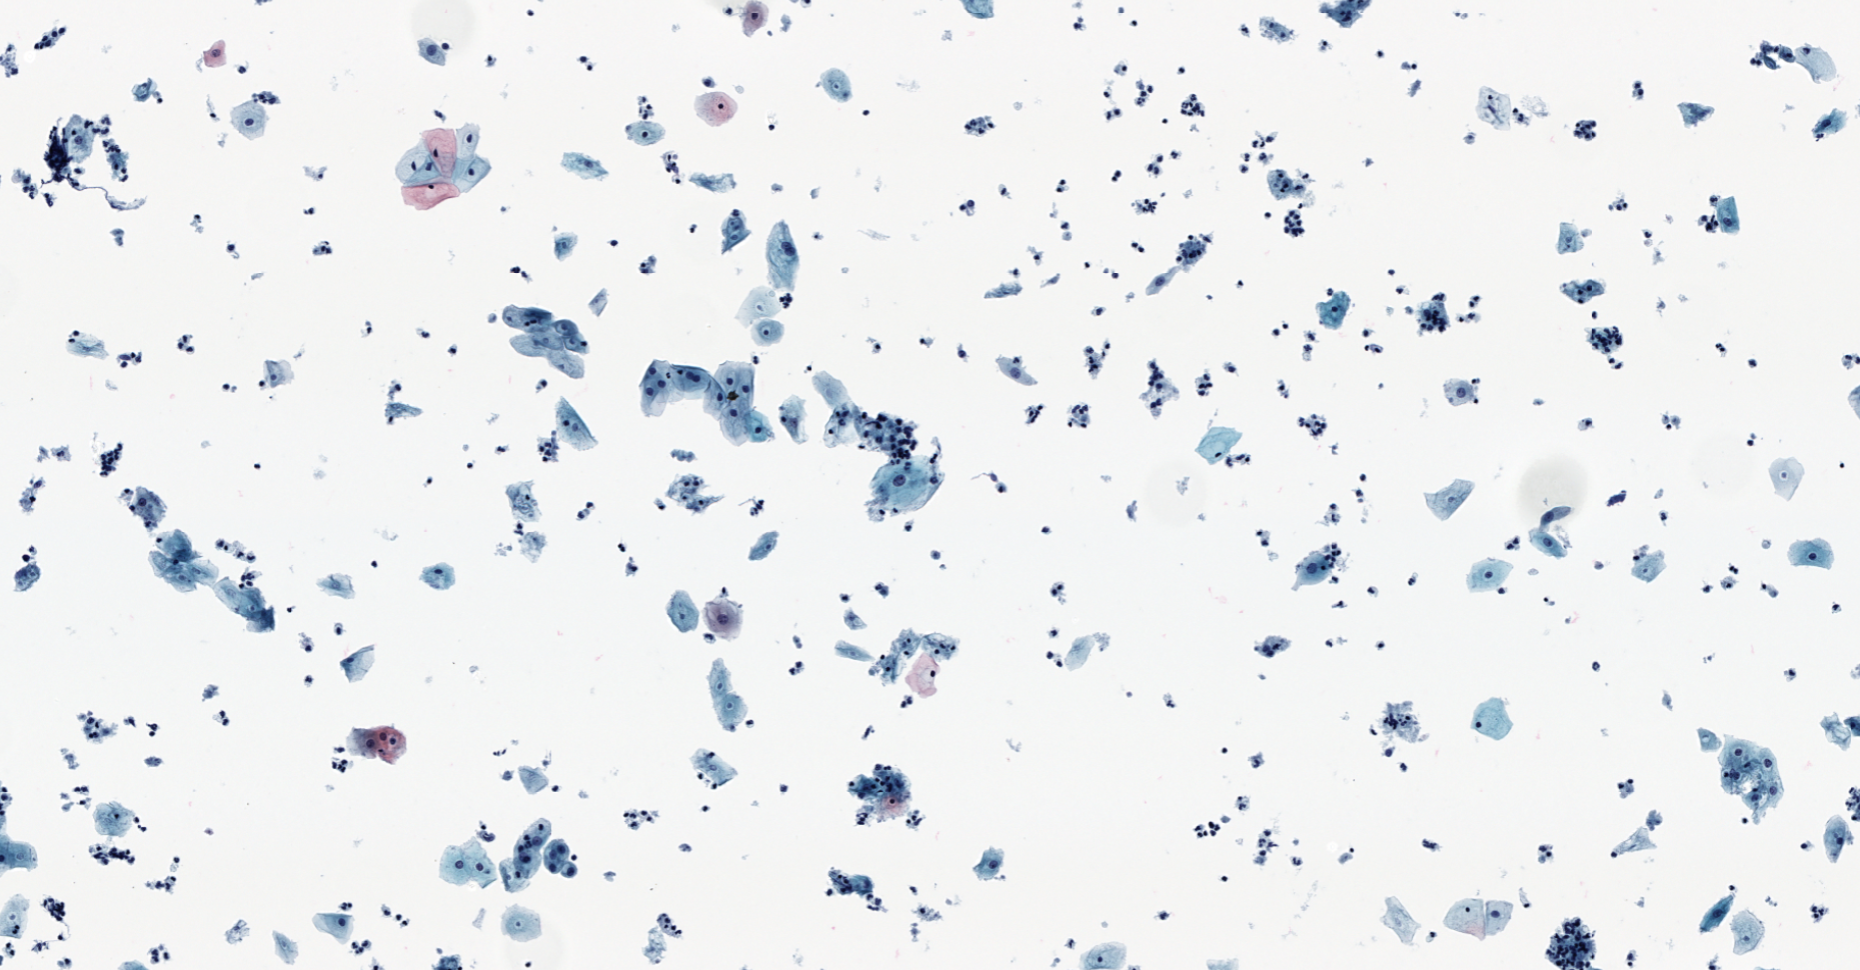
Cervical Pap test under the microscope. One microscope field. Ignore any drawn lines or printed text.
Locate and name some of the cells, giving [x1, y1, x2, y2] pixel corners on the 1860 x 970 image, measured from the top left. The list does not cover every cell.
1. Squamous metaplasia: [396, 20, 473, 72]
2. Intermediate squamous cell(s): [839, 442, 948, 543]